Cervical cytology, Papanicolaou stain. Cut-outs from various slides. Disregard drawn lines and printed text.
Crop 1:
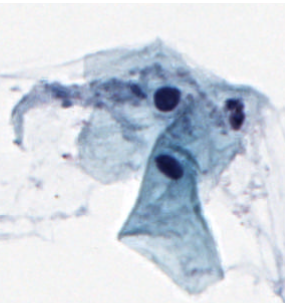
The finding here is intermediate squamous cell(s).
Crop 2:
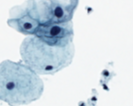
The finding here is intermediate squamous cell(s).
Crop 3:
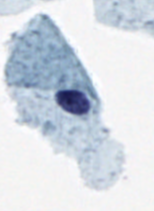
Seen here: superficial squamous cell(s) (category: normal cellular component).
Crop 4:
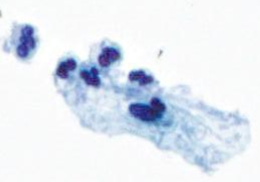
Interpretation: neutrophil(s).
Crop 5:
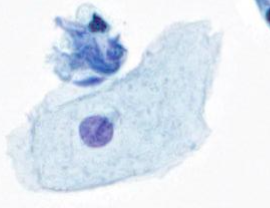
Intermediate squamous cell(s).